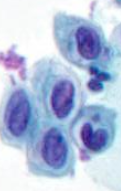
Gynecologic cytology (Pap test).
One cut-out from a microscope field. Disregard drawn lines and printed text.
The finding here is atypical squamous cells, cannot exclude HSIL (ASC-H).